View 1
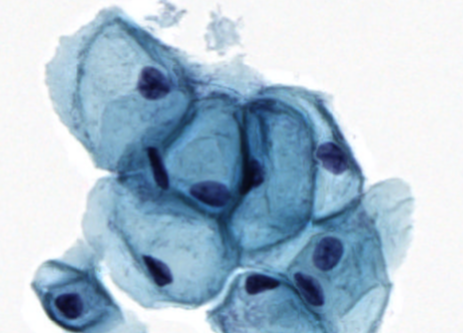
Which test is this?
Papanicolaou-stained cervical cytology.
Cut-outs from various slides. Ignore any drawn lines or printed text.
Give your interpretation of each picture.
This shows intermediate squamous cell(s).
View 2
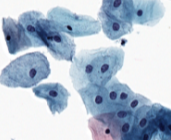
This shows intermediate squamous cell(s).
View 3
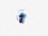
Polymorphonuclear neutrophil(s).
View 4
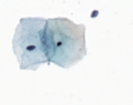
This shows superficial squamous cell(s).
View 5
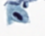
Seen here: ASC-H (category: epithelial cell abnormality, squamous).
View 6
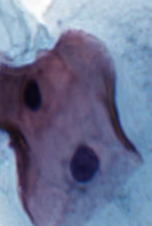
Read as superficial squamous cell(s).
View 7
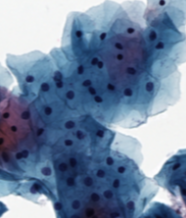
This shows intermediate squamous cell(s).
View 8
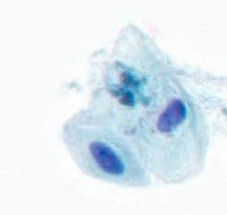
Intermediate squamous cell(s). Category: normal cellular component.